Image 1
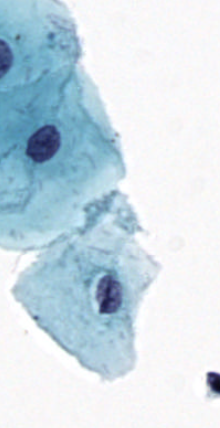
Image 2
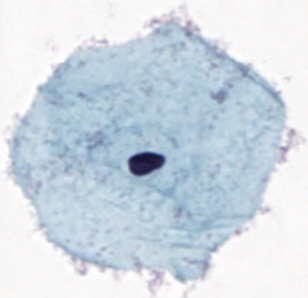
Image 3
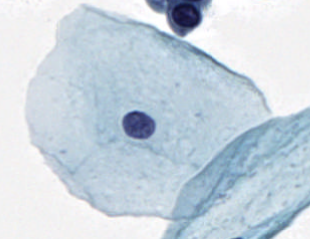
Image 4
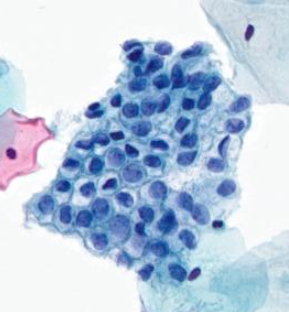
Cervical Pap test under the microscope.
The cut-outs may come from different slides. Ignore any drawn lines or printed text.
{"image_1": "intermediate squamous cell(s)", "image_2": "intermediate squamous cell(s)", "image_3": "intermediate squamous cell(s)", "image_4": "endocervical cell(s)"}